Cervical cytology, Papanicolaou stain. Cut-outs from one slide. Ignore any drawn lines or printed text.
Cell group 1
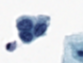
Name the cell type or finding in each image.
Seen here: HSIL (category: epithelial cell abnormality, squamous).
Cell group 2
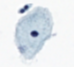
Superficial squamous cell(s). Category: normal cellular component.
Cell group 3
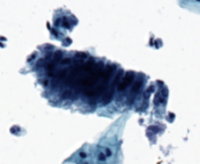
Endocervical cell(s). Category: normal cellular component.
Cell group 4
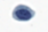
Seen here: ASC-H (category: epithelial cell abnormality, squamous).
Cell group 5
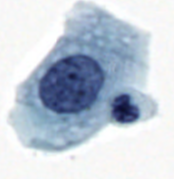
The finding here is ASC-H.